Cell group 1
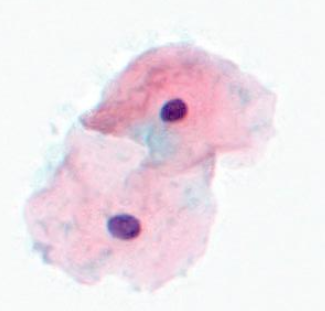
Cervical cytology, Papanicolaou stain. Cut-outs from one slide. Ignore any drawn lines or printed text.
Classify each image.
Interpretation: superficial squamous cell(s).
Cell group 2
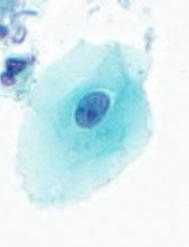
Seen here: intermediate squamous cell(s) (category: normal cellular component).
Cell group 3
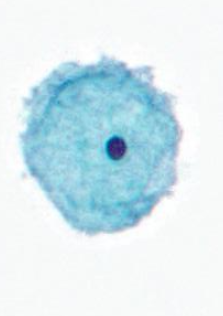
Shift in flora suggestive of bacterial vaginosis.
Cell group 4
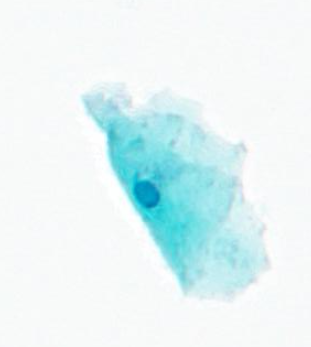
Interpretation: superficial squamous cell(s).